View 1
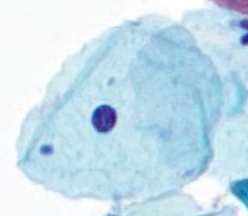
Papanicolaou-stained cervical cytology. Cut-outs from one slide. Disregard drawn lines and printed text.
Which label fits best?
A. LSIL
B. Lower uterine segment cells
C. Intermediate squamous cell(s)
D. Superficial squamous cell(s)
D. Superficial squamous cell(s)
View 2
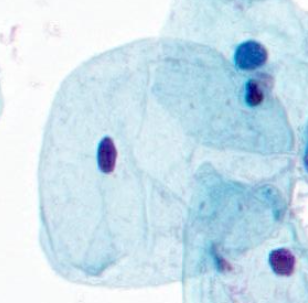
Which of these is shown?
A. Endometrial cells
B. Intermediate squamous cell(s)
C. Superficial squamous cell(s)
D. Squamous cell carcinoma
C. Superficial squamous cell(s)